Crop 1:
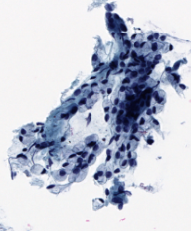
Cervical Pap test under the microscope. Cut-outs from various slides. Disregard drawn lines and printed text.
Finding: endocervical glandular cell(s)
Category: normal cellular component
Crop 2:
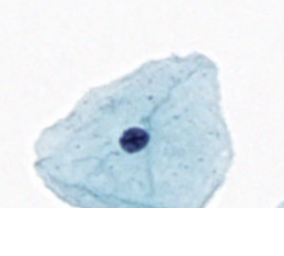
Finding: intermediate squamous cell(s)
Category: normal cellular component
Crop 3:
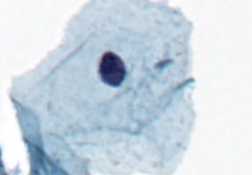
Finding: intermediate squamous cell(s)
Category: normal cellular component